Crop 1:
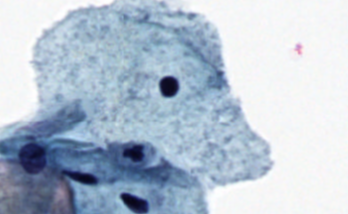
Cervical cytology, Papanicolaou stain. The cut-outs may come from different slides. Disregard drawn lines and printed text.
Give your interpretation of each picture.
This shows superficial squamous cell(s).
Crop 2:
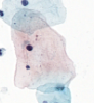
This shows superficial squamous cell(s).
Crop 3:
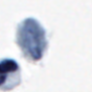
The finding here is Trichomonas vaginalis.
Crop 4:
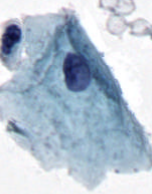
The finding here is intermediate squamous cell(s).
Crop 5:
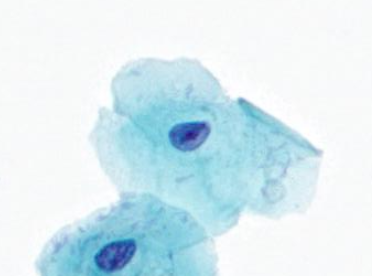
Read as intermediate squamous cell(s).